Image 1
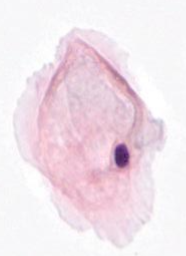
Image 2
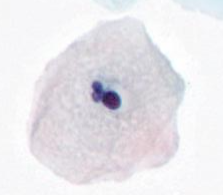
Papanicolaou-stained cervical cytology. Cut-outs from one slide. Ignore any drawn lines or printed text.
Image 1: superficial squamous cell(s)
Image 2: superficial squamous cell(s)